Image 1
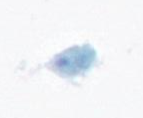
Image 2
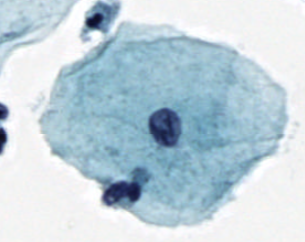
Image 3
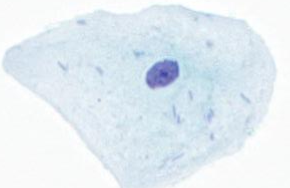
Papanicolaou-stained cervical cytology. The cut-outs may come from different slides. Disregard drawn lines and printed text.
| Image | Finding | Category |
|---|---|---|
| 1 | Trichomonas vaginalis | organism |
| 2 | intermediate squamous cell(s) | normal cellular component |
| 3 | intermediate squamous cell(s) | normal cellular component |